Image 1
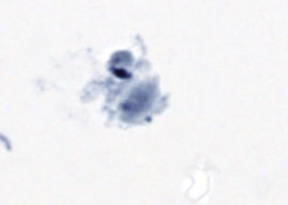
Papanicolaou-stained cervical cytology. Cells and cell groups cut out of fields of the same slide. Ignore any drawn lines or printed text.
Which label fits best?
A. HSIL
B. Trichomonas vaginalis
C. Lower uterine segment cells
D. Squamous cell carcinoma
B. Trichomonas vaginalis
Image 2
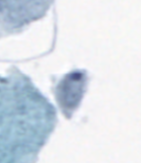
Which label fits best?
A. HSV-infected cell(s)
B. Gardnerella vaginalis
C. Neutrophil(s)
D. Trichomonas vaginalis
D. Trichomonas vaginalis
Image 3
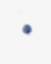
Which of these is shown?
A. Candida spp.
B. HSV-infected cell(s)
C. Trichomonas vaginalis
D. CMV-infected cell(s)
C. Trichomonas vaginalis